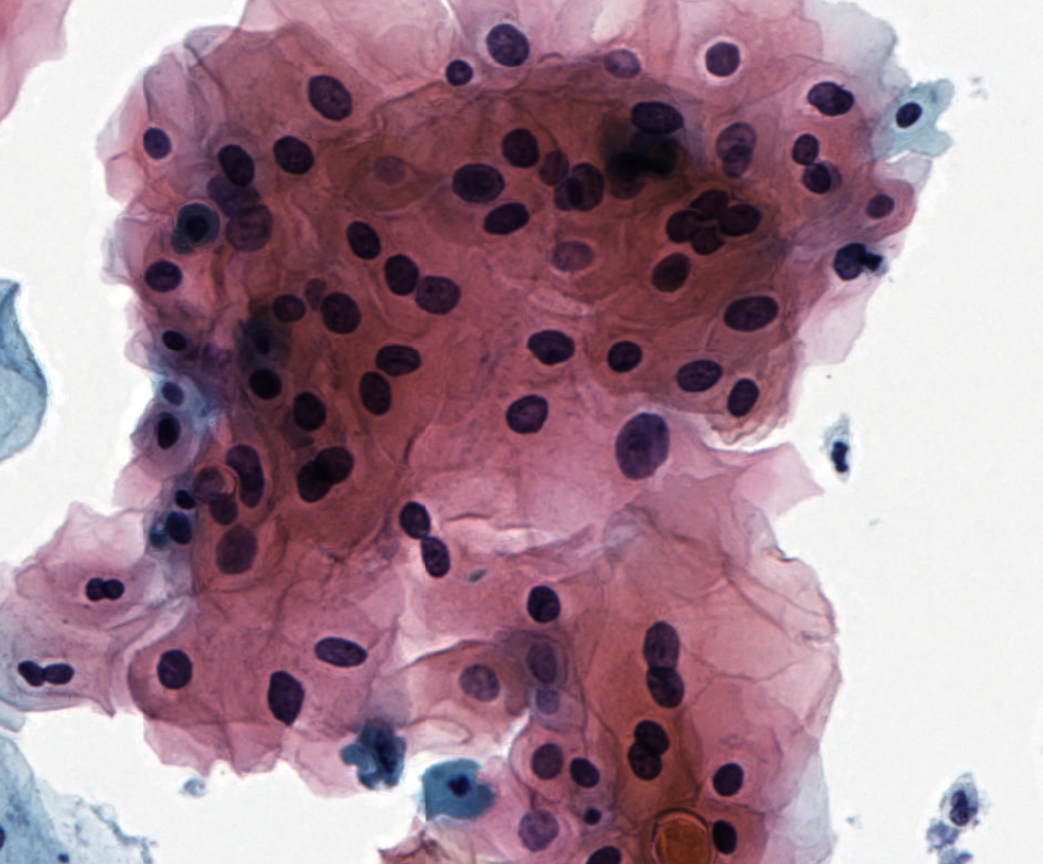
Cervical Pap test under the microscope.
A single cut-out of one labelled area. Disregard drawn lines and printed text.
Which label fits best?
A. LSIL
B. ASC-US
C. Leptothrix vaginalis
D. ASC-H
B. ASC-US